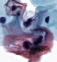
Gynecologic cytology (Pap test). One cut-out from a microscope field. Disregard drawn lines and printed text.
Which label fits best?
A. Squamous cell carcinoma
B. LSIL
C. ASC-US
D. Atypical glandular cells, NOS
B. LSIL